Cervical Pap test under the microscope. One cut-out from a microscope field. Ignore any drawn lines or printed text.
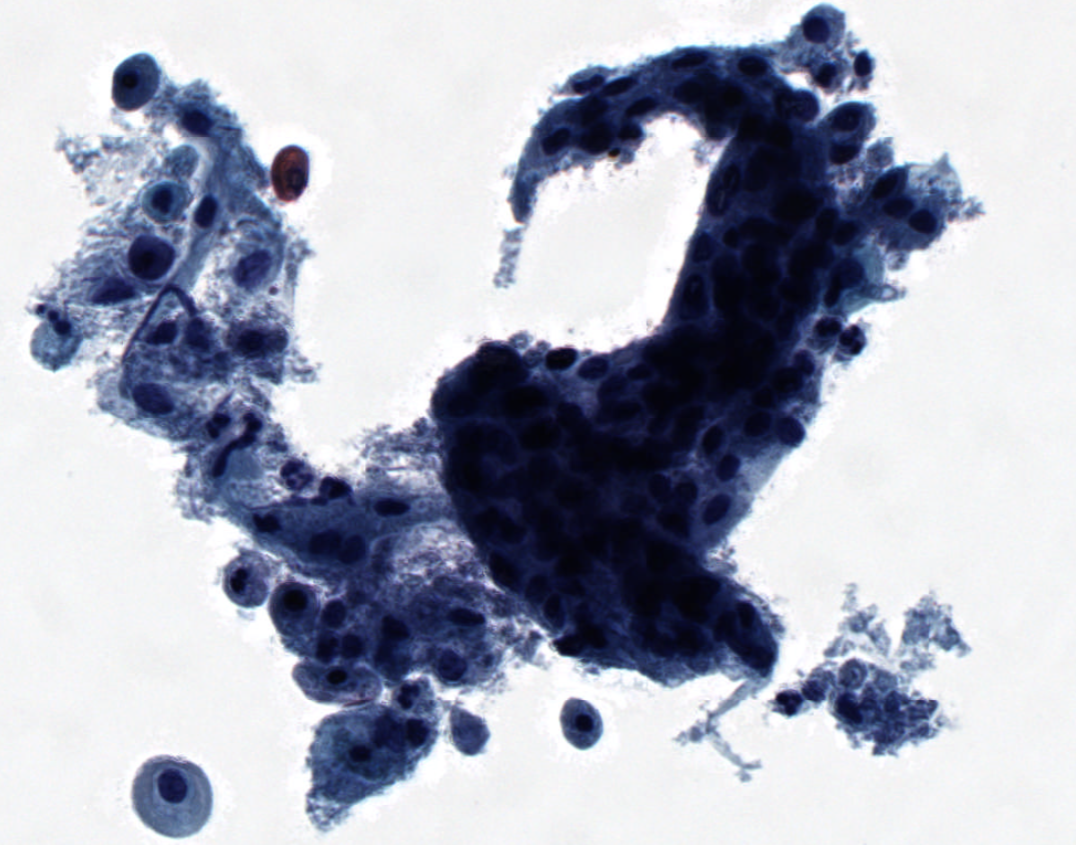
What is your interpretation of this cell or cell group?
The finding here is parabasal cell(s).